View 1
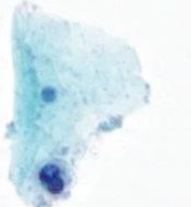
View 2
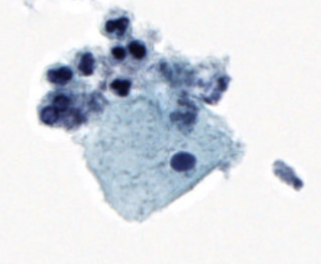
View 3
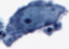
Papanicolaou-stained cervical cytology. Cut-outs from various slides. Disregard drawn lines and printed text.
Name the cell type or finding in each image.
View 1: superficial squamous cell(s)
View 2: intermediate squamous cell(s)
View 3: Gardnerella vaginalis